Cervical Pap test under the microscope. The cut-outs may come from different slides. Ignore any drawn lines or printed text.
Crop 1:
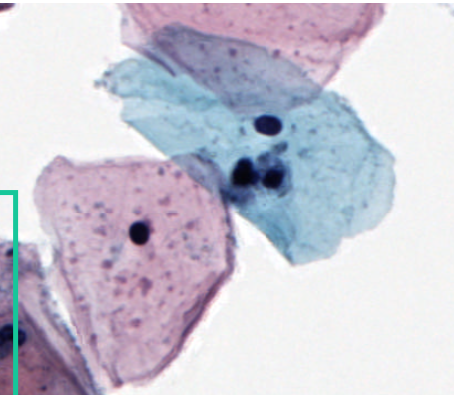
Finding: intermediate squamous cell(s)
Category: normal cellular component
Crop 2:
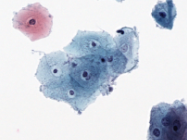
Finding: squamous cell(s) with a perinuclear halo
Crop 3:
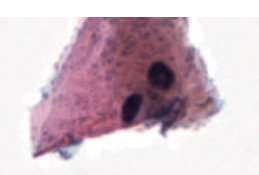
Finding: superficial squamous cell(s)
Category: normal cellular component
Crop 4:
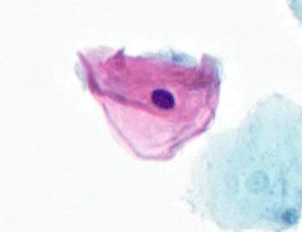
Finding: superficial squamous cell(s)
Category: normal cellular component